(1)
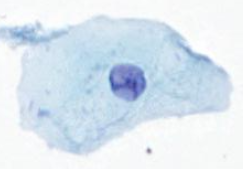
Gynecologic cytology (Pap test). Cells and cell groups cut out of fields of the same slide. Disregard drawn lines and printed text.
Intermediate squamous cell(s).
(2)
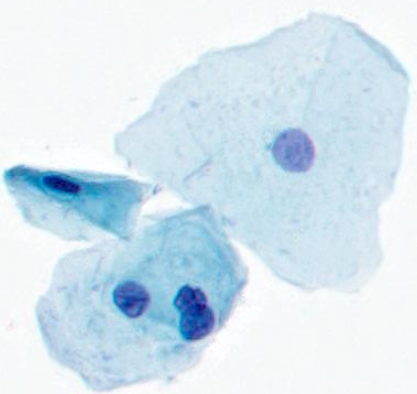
Intermediate squamous cell(s).
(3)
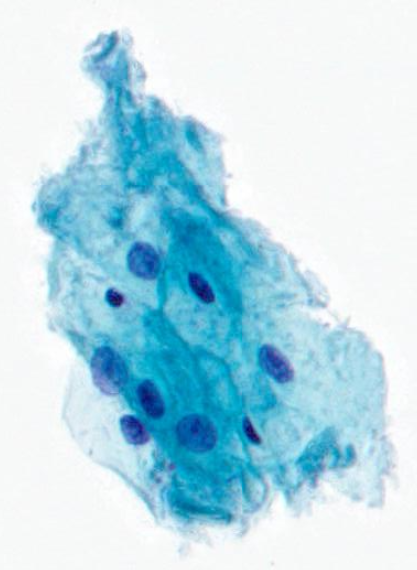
Intermediate squamous cell(s).
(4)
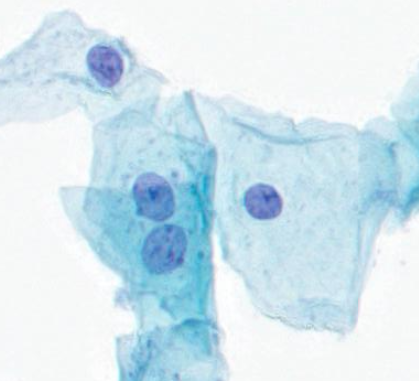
Intermediate squamous cell(s).
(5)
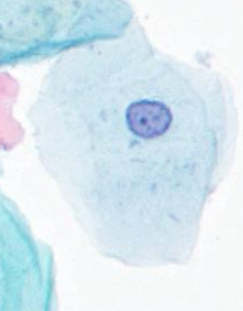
The finding here is intermediate squamous cell(s).